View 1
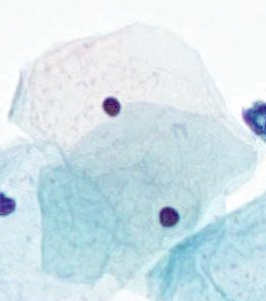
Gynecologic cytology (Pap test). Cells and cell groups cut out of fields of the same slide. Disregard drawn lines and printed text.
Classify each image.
Read as superficial squamous cell(s).
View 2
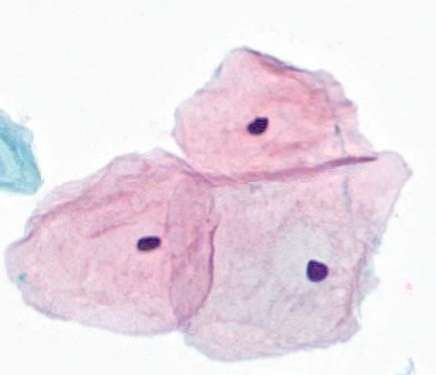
This shows superficial squamous cell(s).